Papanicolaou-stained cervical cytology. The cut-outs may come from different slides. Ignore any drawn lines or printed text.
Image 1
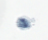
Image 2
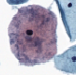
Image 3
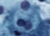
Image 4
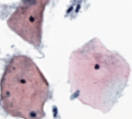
{"image_1": "Trichomonas vaginalis", "image_2": "Gardnerella vaginalis", "image_3": "intermediate squamous cell(s)", "image_4": "superficial squamous cell(s)"}